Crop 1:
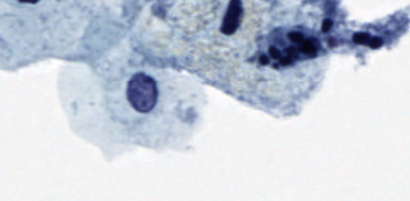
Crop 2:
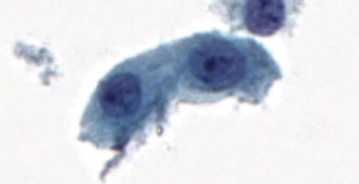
Gynecologic cytology (Pap test).
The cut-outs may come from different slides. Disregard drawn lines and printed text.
Crop 1: superficial squamous cell(s)
Crop 2: squamous metaplasia